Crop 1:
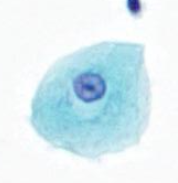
Cervical cytology, Papanicolaou stain.
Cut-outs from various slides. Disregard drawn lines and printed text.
Seen here: squamous metaplasia (category: non-neoplastic finding).
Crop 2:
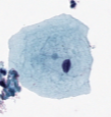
This shows intermediate squamous cell(s).
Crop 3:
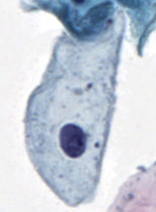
Read as intermediate squamous cell(s).
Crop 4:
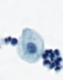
Seen here: parabasal cell(s) (category: normal cellular component).
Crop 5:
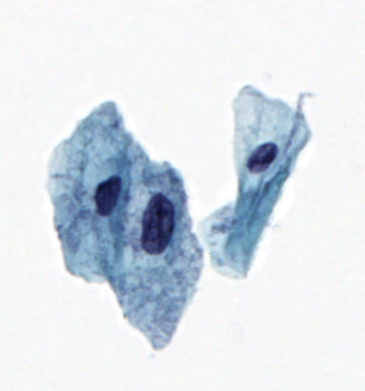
The finding here is intermediate squamous cell(s).